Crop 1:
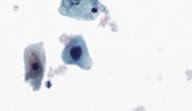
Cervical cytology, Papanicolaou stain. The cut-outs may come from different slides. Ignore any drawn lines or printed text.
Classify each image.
Interpretation: low-grade squamous intraepithelial lesion (LSIL).
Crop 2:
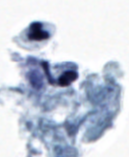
Neutrophil(s).
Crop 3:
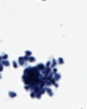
Read as neutrophil(s).
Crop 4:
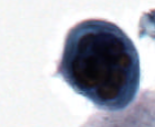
HSIL.
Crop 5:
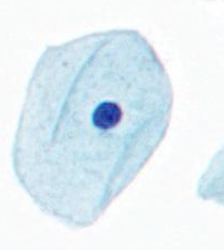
Intermediate squamous cell(s). Category: normal cellular component.